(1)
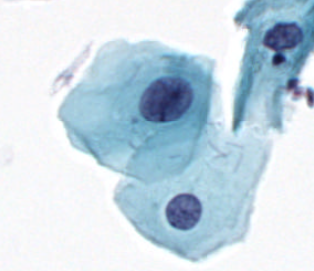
Pap test, light microscopy.
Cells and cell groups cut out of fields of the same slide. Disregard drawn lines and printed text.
{"finding": "intermediate squamous cell(s)", "category": "normal cellular component"}
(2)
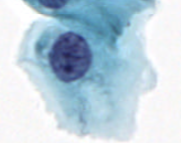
{"finding": "intermediate squamous cell(s)", "category": "normal cellular component"}
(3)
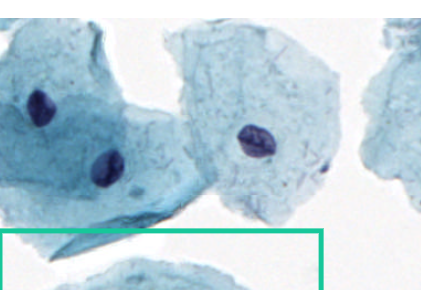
{"finding": "intermediate squamous cell(s)", "category": "normal cellular component"}